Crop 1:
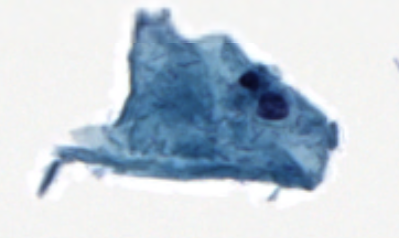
Papanicolaou-stained cervical cytology.
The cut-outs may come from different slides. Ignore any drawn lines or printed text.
The finding here is intermediate squamous cell(s).
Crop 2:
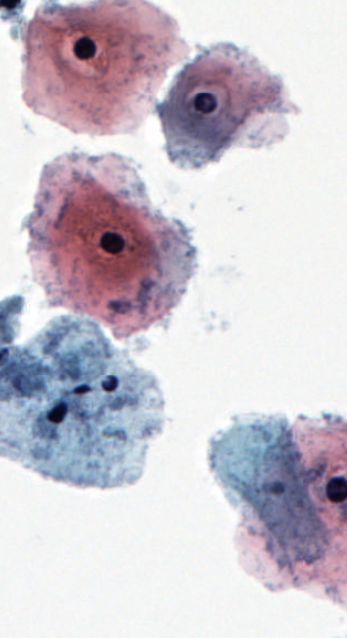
Gardnerella vaginalis (shift in flora suggestive of bacterial vaginosis).
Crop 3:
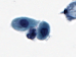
The finding here is squamous metaplasia.
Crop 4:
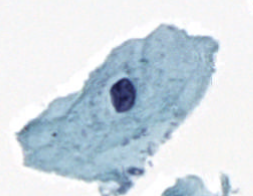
This shows intermediate squamous cell(s).
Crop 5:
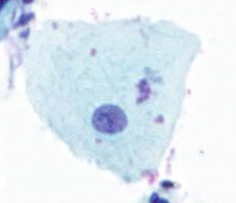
The finding here is intermediate squamous cell(s).
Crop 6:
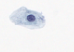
Interpretation: parabasal cell(s).